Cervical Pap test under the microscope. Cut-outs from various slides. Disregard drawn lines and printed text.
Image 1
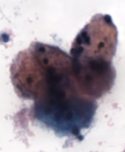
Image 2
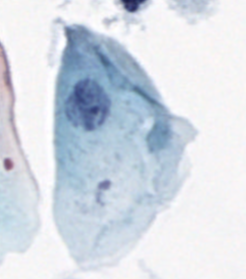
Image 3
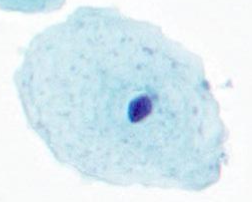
Image 1: Gardnerella vaginalis (shift in flora suggestive of bacterial vaginosis)
Image 2: intermediate squamous cell(s)
Image 3: superficial squamous cell(s)